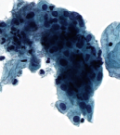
Cervical Pap test under the microscope.
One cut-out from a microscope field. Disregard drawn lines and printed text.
The finding here is squamous metaplasia.